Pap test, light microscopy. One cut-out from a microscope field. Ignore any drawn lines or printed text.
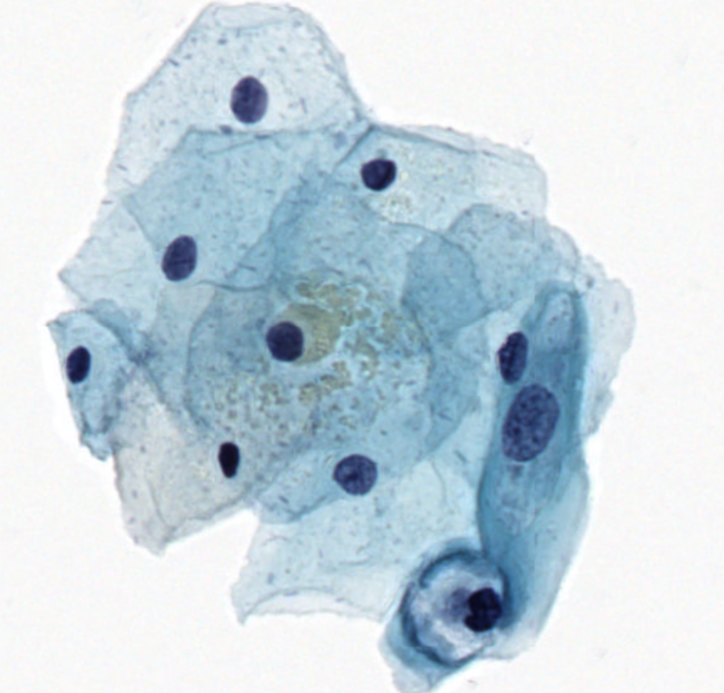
Finding: atypical squamous cells of undetermined significance (ASC-US)
Category: epithelial cell abnormality, squamous